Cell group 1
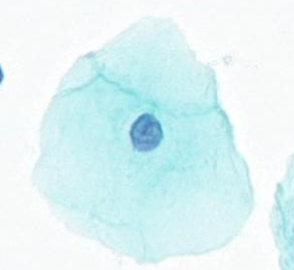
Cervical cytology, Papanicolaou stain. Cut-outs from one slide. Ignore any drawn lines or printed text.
Finding: intermediate squamous cell(s)
Category: normal cellular component
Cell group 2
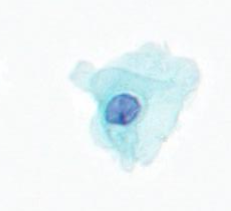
Finding: intermediate squamous cell(s)
Category: normal cellular component
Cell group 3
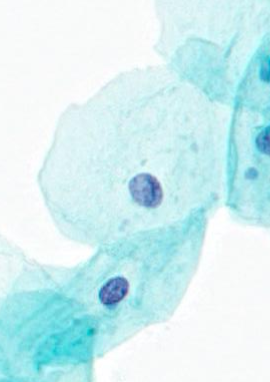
Finding: intermediate squamous cell(s)
Category: normal cellular component